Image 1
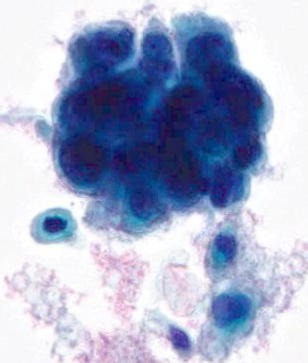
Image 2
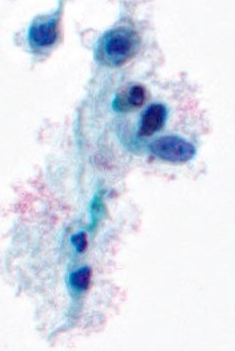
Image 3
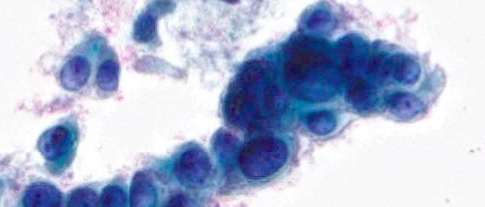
Papanicolaou-stained cervical cytology.
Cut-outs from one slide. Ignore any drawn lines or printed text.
Image 1: HSIL
Image 2: HSIL
Image 3: HSIL